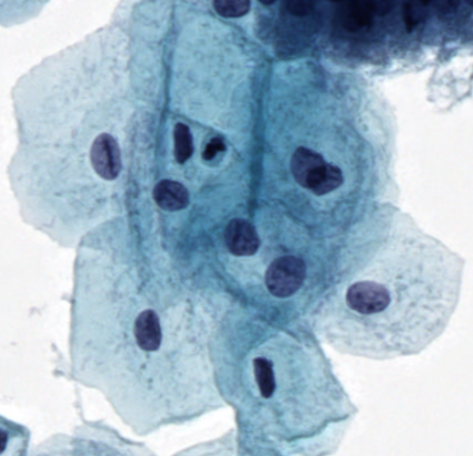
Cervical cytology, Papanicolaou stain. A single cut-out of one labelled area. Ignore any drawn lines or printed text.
Intermediate squamous cell(s). Category: normal cellular component.